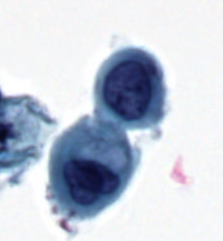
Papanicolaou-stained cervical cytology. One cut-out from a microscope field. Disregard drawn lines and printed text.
Interpretation: ASC-H.